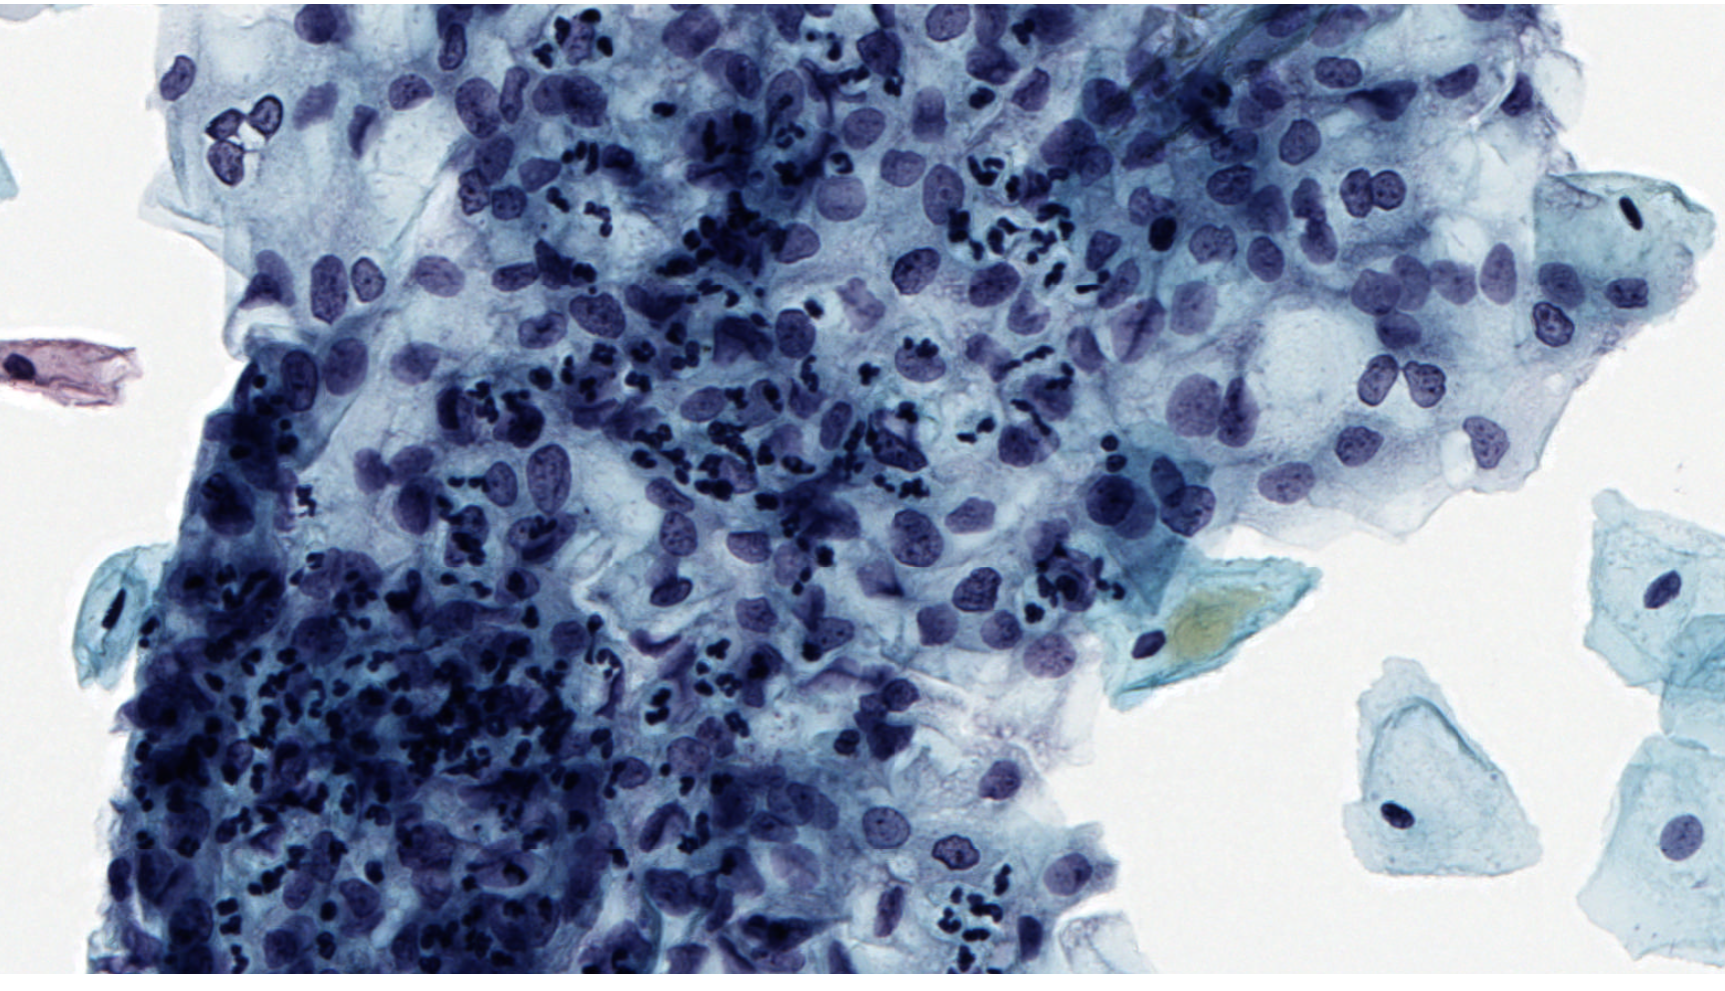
Cervical cytology, Papanicolaou stain.
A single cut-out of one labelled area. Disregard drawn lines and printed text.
The finding here is squamous cell(s) with repair.